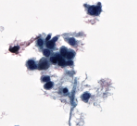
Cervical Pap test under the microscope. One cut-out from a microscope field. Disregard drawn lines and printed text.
Seen here: parabasal cell(s) (category: normal cellular component).